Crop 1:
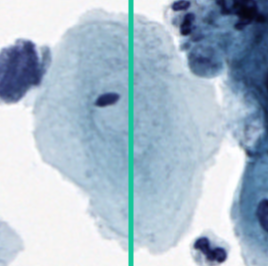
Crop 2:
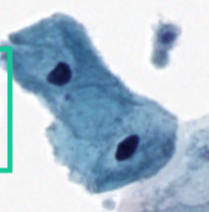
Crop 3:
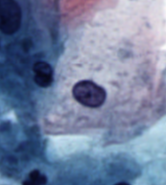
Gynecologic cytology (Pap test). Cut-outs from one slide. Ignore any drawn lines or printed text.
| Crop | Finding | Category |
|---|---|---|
| 1 | superficial squamous cell(s) | normal cellular component |
| 2 | intermediate squamous cell(s) | normal cellular component |
| 3 | intermediate squamous cell(s) | normal cellular component |